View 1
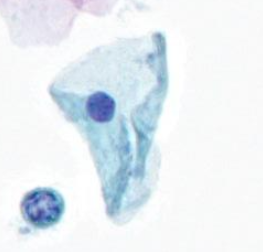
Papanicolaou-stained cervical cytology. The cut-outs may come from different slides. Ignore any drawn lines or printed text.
Intermediate squamous cell(s).
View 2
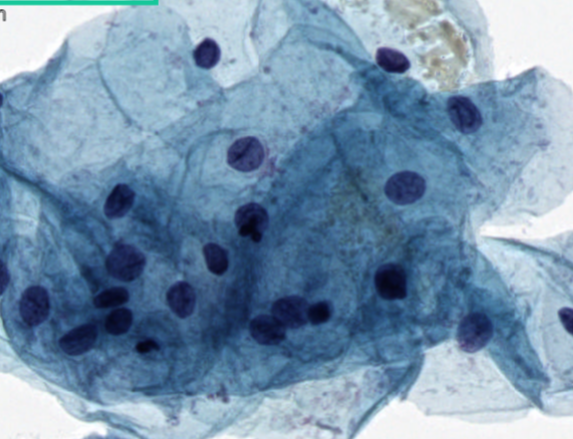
Intermediate squamous cell(s). Category: normal cellular component.
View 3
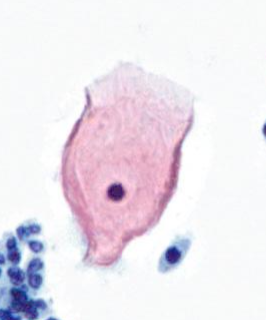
Superficial squamous cell(s).
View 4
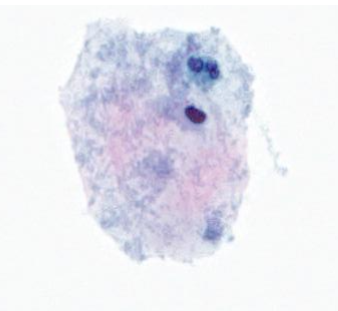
Gardnerella vaginalis. Category: organism.
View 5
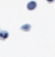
Trichomonas vaginalis.